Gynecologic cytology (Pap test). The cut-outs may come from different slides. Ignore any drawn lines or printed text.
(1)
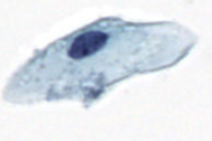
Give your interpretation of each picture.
The finding here is intermediate squamous cell(s).
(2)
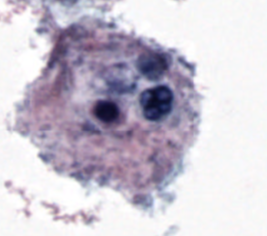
Gardnerella vaginalis (shift in flora suggestive of bacterial vaginosis).
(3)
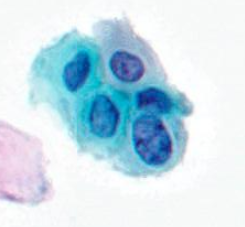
Low-grade squamous intraepithelial lesion (LSIL). Category: epithelial cell abnormality, squamous.
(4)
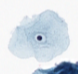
This shows squamous cell(s) with a perinuclear halo.
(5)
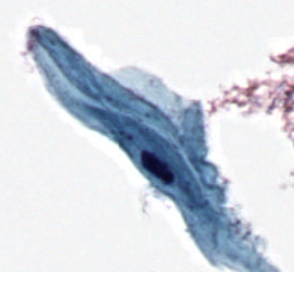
The finding here is intermediate squamous cell(s).